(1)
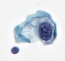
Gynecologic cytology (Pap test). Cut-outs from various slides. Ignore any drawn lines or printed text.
{"finding": "LSIL", "category": "epithelial cell abnormality, squamous"}
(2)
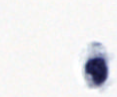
{"finding": "neutrophil(s)"}
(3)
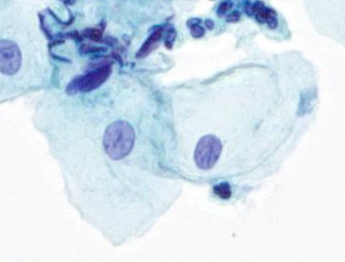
{"finding": "intermediate squamous cell(s)", "category": "normal cellular component"}